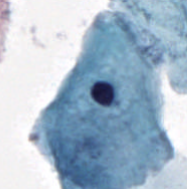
Gynecologic cytology (Pap test).
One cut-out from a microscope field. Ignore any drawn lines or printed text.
Seen here: superficial squamous cell(s) (category: normal cellular component).